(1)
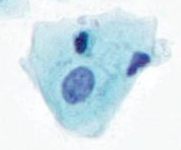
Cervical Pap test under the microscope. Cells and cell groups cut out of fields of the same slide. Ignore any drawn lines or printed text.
{"finding": "intermediate squamous cell(s)", "category": "normal cellular component"}
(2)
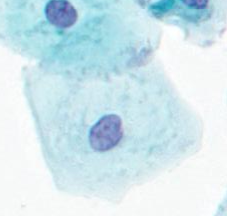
{"finding": "intermediate squamous cell(s)", "category": "normal cellular component"}